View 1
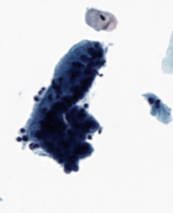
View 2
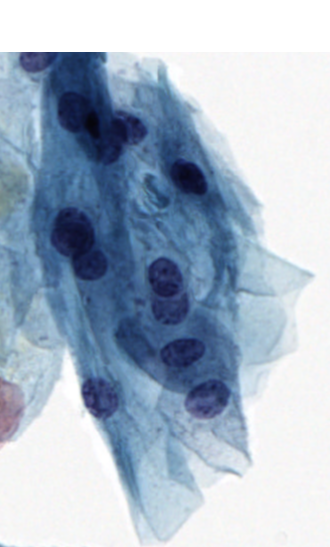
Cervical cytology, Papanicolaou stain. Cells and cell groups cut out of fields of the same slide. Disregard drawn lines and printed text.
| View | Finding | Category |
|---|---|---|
| 1 | endocervical glandular cell(s) | normal cellular component |
| 2 | ASC-US | epithelial cell abnormality, squamous |